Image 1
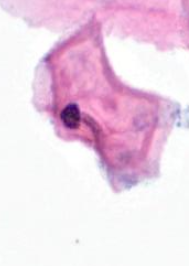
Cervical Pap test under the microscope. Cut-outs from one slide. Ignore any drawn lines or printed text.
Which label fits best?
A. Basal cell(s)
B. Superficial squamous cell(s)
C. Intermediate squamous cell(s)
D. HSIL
B. Superficial squamous cell(s)
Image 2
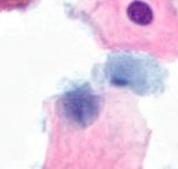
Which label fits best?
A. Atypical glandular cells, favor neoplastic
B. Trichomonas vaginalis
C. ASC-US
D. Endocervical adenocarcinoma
B. Trichomonas vaginalis